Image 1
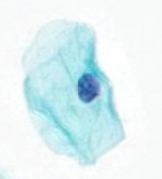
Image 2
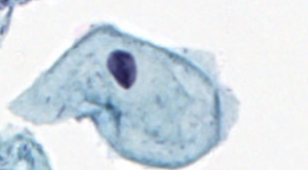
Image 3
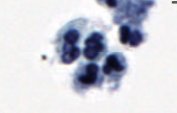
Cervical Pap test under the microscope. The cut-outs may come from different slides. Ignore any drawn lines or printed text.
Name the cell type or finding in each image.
Image 1: intermediate squamous cell(s)
Image 2: intermediate squamous cell(s)
Image 3: polymorphonuclear neutrophil(s)